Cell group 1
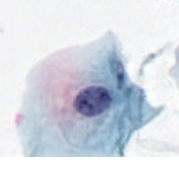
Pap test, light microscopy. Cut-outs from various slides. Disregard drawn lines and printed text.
Finding: intermediate squamous cell(s)
Category: normal cellular component
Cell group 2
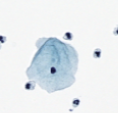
Finding: superficial squamous cell(s)
Category: normal cellular component